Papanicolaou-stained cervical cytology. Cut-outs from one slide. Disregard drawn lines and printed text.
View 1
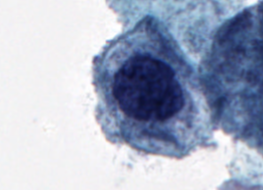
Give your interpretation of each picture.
LSIL.
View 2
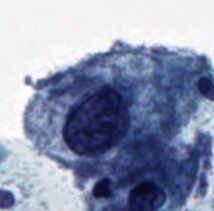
Read as LSIL.
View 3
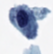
Interpretation: LSIL.
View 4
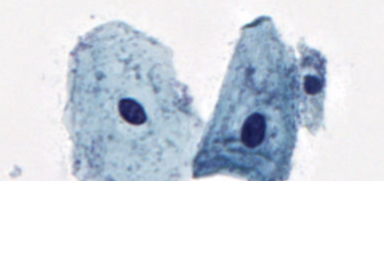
Interpretation: intermediate squamous cell(s).
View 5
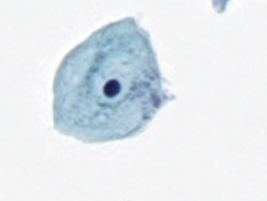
Superficial squamous cell(s). Category: normal cellular component.